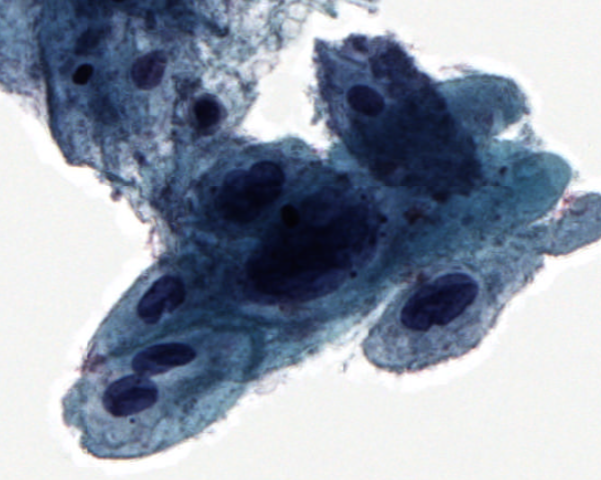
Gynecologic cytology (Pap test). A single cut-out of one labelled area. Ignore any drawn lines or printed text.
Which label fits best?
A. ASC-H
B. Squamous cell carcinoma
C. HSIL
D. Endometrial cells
A. ASC-H